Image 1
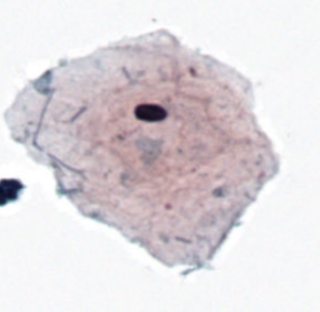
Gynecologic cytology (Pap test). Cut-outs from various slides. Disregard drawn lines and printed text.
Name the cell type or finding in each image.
Superficial squamous cell(s). Category: normal cellular component.
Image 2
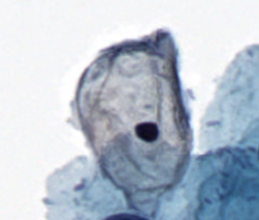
The finding here is superficial squamous cell(s).
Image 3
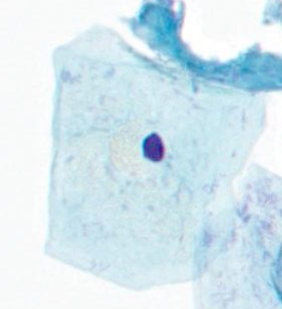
This shows superficial squamous cell(s).